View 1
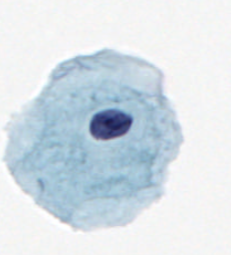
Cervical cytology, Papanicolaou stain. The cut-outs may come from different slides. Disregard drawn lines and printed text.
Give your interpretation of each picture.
The finding here is intermediate squamous cell(s).
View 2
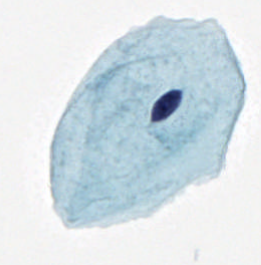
This shows superficial squamous cell(s).
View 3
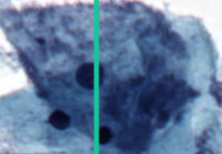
Interpretation: shift in flora suggestive of bacterial vaginosis.
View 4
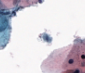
Trichomonas vaginalis. Category: organism.
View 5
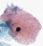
This shows superficial squamous cell(s).